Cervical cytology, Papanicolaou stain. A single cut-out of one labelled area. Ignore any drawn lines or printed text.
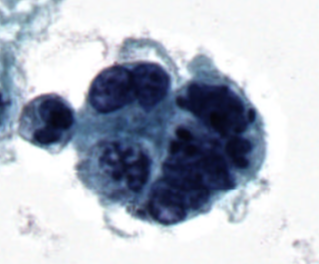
{"finding": "squamous cell carcinoma", "category": "epithelial cell abnormality, squamous"}